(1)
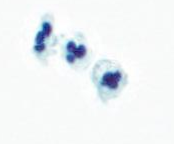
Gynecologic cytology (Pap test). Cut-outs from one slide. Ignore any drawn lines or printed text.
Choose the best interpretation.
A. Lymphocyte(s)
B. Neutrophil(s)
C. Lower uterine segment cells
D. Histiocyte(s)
B. Neutrophil(s)
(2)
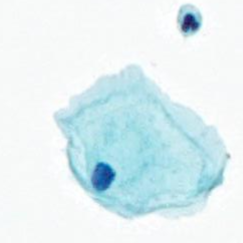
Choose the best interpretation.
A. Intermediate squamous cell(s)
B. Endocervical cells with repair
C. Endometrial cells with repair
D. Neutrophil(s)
A. Intermediate squamous cell(s)